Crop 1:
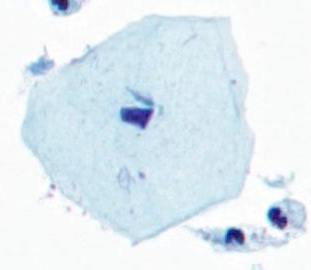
Gynecologic cytology (Pap test).
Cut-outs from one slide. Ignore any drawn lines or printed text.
Intermediate squamous cell(s). Category: normal cellular component.
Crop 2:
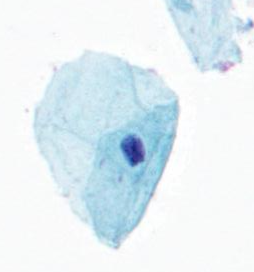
The finding here is intermediate squamous cell(s).